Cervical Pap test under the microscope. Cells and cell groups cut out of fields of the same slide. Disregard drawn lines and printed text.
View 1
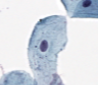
The finding here is intermediate squamous cell(s).
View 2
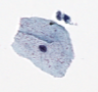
The finding here is intermediate squamous cell(s).
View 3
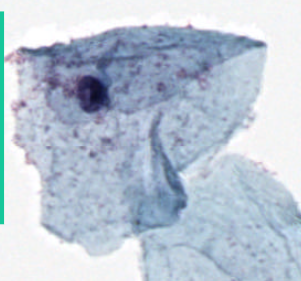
Intermediate squamous cell(s). Category: normal cellular component.
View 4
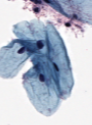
Seen here: intermediate squamous cell(s) (category: normal cellular component).
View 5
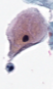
Superficial squamous cell(s).